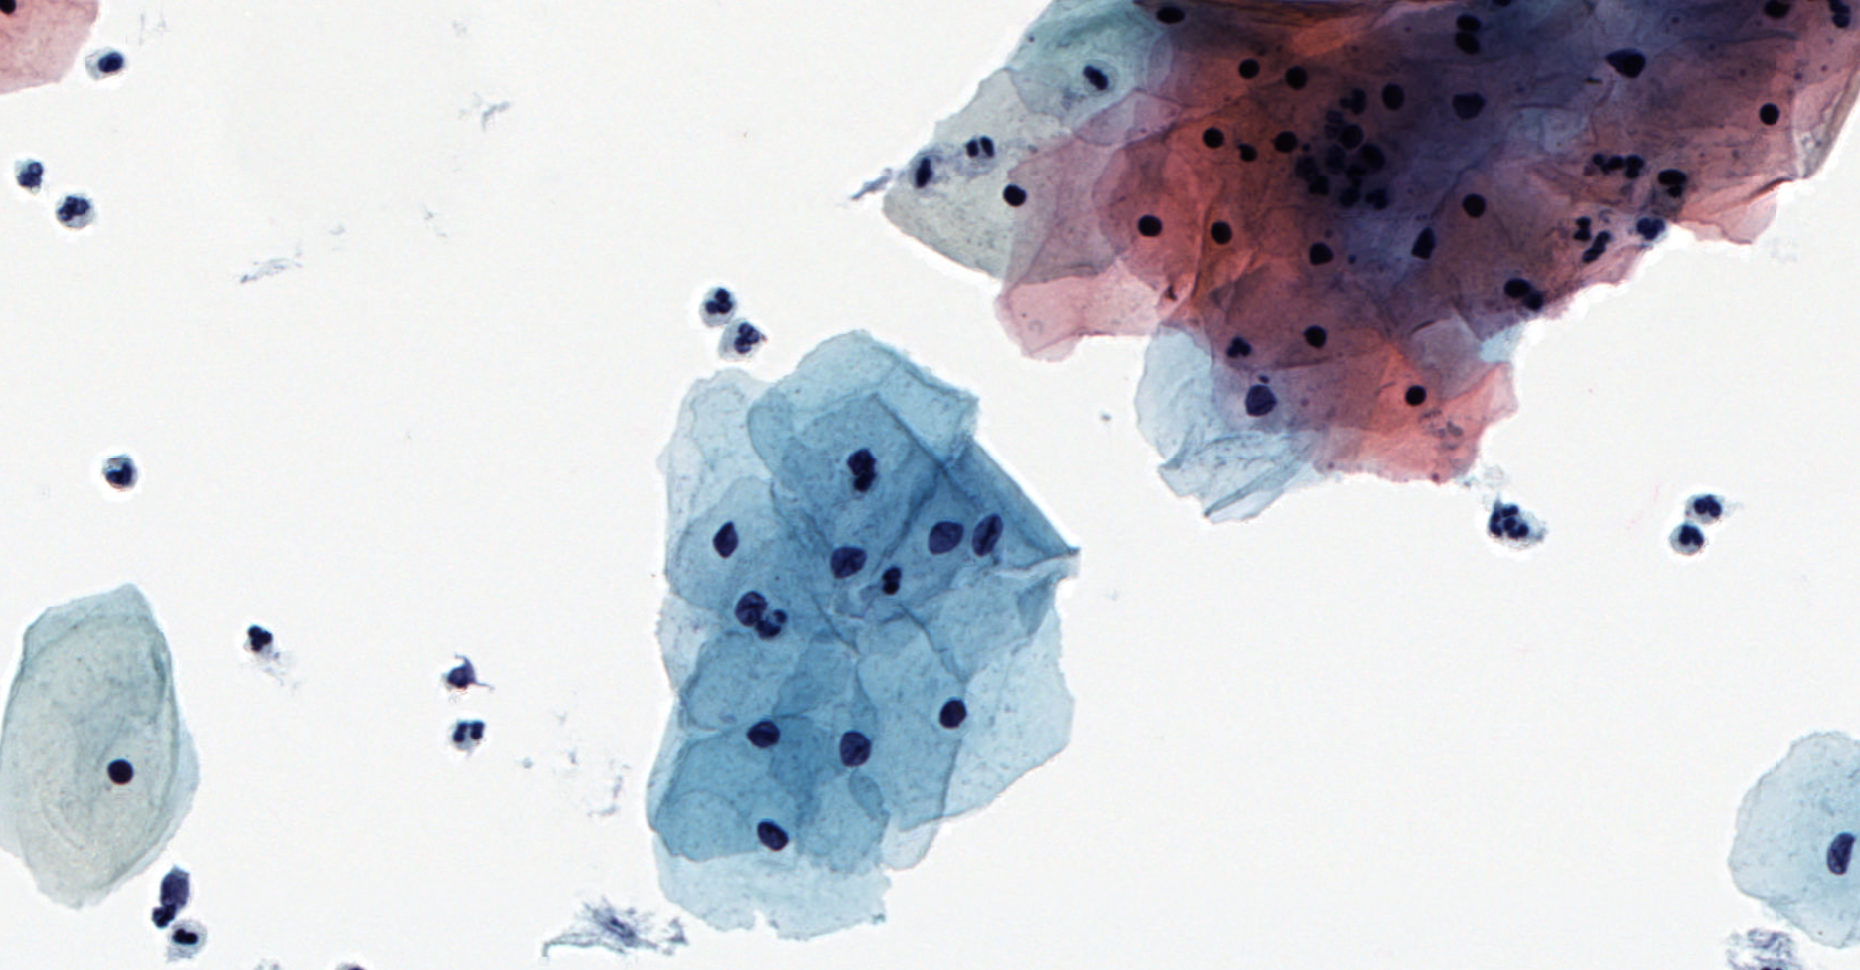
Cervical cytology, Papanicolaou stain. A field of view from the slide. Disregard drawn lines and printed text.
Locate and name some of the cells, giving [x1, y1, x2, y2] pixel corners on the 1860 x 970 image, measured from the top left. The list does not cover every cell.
- [0, 558, 238, 958]: superficial squamous cell(s)
- [527, 359, 1088, 930]: intermediate squamous cell(s)
- [876, 53, 1193, 300]: superficial squamous cell(s)
- [1698, 698, 1860, 970]: intermediate squamous cell(s)